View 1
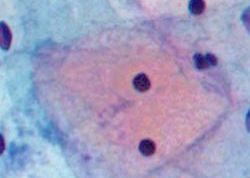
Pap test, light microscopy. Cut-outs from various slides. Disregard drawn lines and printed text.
This shows superficial squamous cell(s).
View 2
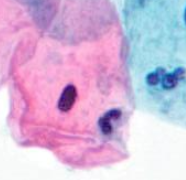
Interpretation: superficial squamous cell(s).
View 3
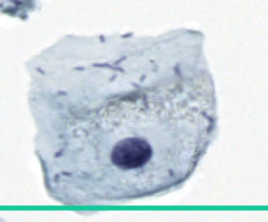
The finding here is intermediate squamous cell(s).
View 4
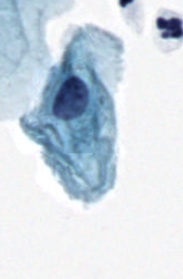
Seen here: intermediate squamous cell(s) (category: normal cellular component).
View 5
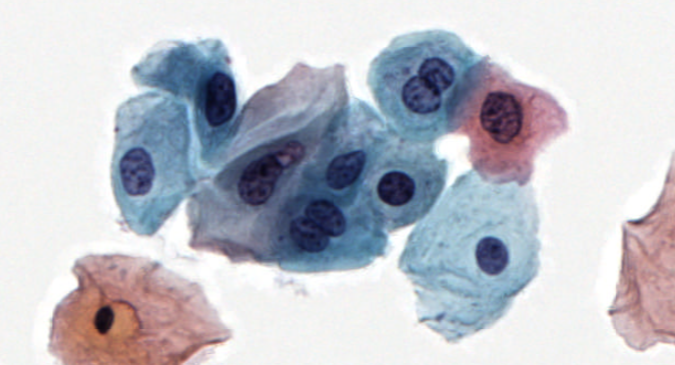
Seen here: LSIL (category: epithelial cell abnormality, squamous).
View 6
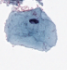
The finding here is intermediate squamous cell(s).